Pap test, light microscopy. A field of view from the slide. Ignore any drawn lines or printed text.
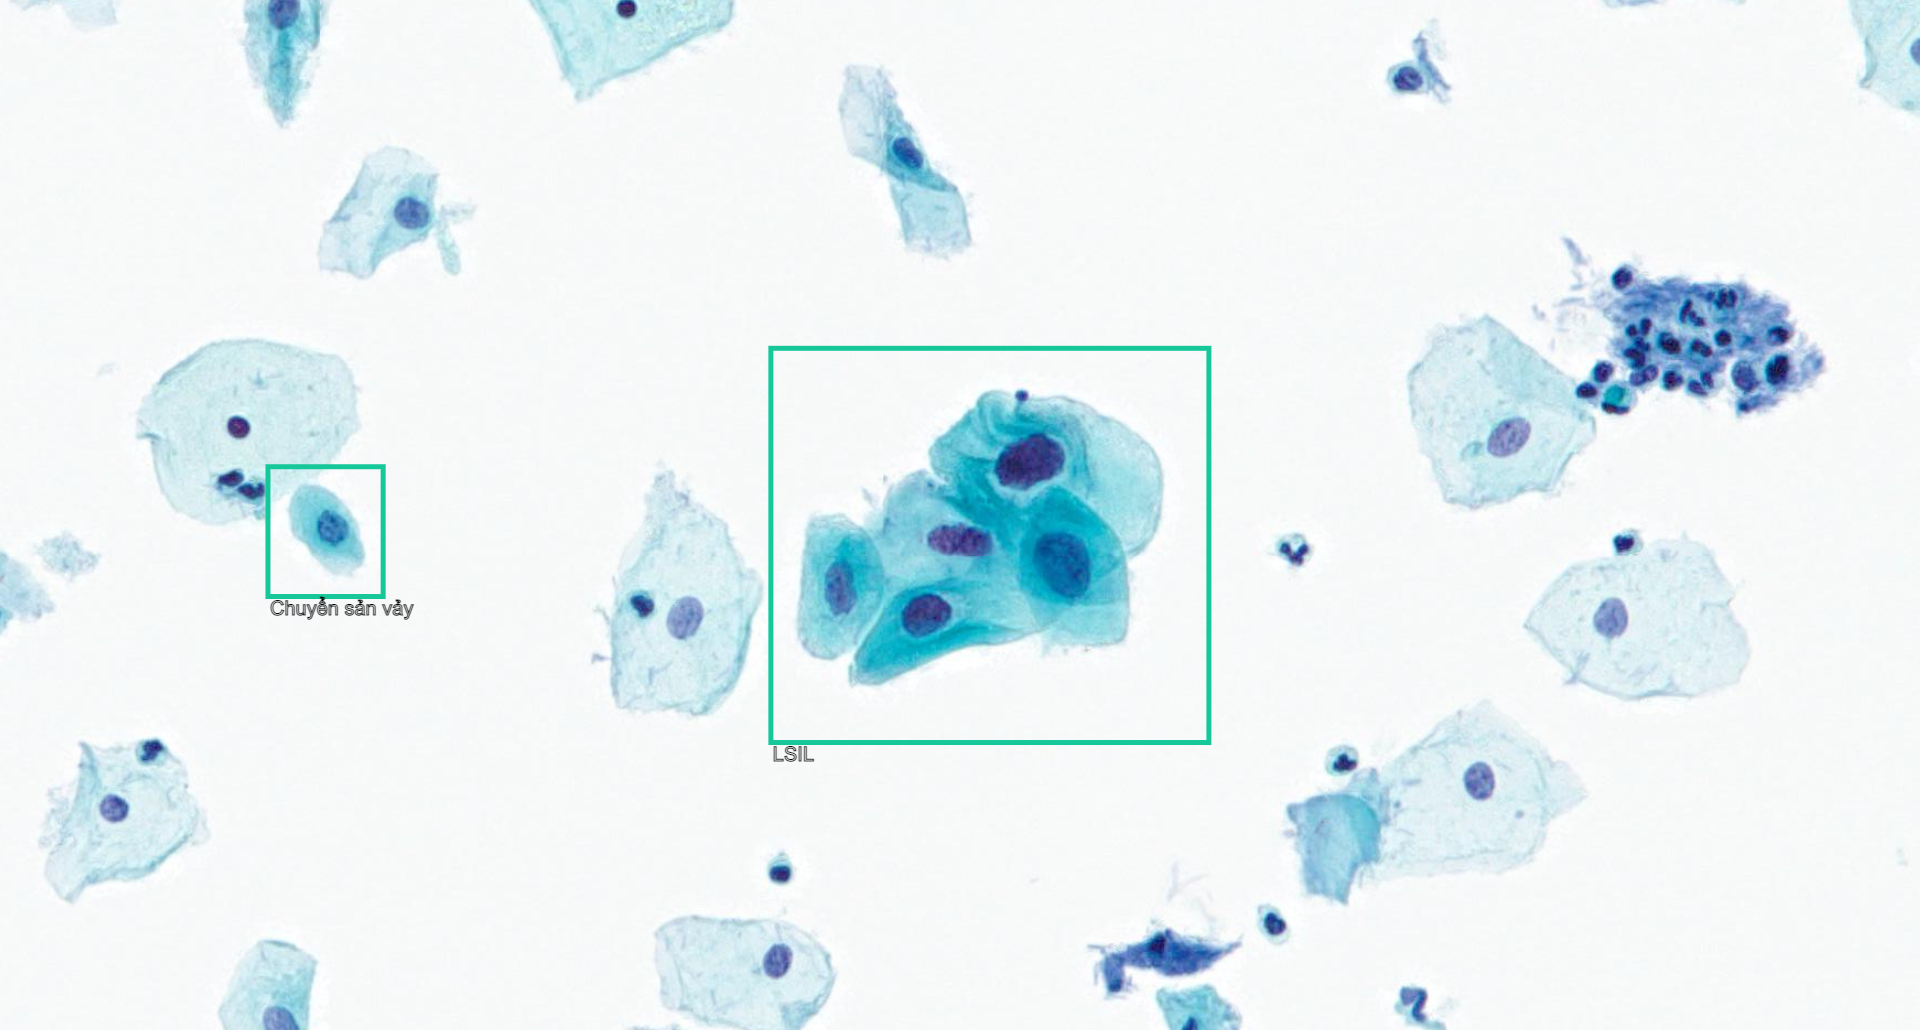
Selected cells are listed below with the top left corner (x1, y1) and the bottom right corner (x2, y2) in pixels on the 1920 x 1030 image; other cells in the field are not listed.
1. Atypical squamous cells, cannot exclude HSIL (ASC-H): x1=268, y1=467, x2=383, y2=597
2. Low-grade squamous intraepithelial lesion (LSIL): x1=771, y1=348, x2=1209, y2=743